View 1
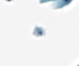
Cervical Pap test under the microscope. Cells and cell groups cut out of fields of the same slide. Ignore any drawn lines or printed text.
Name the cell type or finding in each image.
Interpretation: Trichomonas vaginalis.
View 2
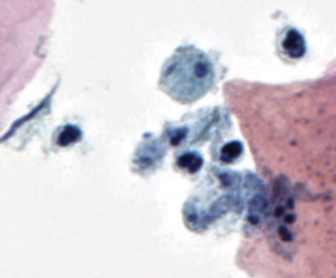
This shows Trichomonas vaginalis.
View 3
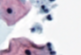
Read as Trichomonas vaginalis.
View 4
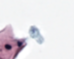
The finding here is Trichomonas vaginalis.
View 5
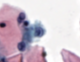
Interpretation: Trichomonas vaginalis.
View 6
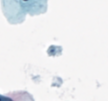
Interpretation: Trichomonas vaginalis.